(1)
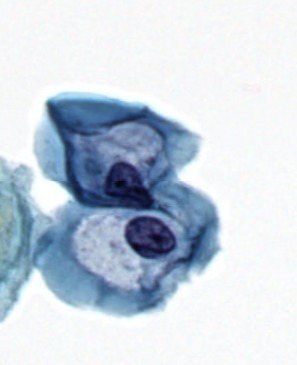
Gynecologic cytology (Pap test).
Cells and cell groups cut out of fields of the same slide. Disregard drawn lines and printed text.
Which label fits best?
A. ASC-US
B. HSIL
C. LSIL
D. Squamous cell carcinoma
C. LSIL
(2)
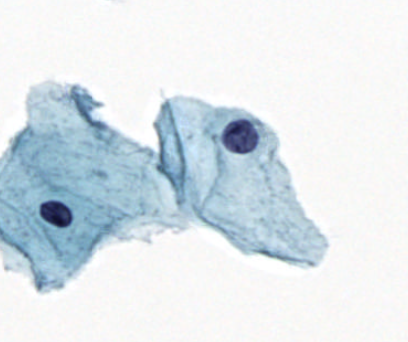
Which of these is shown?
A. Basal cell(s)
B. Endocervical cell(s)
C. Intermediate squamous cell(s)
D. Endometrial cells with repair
C. Intermediate squamous cell(s)
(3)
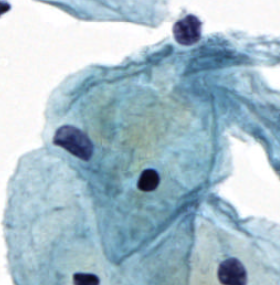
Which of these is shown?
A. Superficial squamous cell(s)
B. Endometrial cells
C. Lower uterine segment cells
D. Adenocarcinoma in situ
A. Superficial squamous cell(s)